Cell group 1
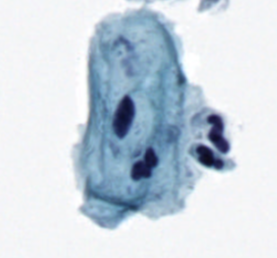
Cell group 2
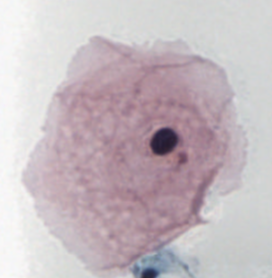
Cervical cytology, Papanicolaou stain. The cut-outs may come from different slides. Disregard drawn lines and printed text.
Cell group 1: intermediate squamous cell(s)
Cell group 2: superficial squamous cell(s)